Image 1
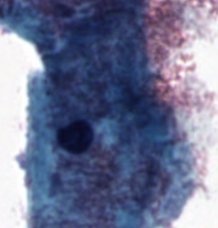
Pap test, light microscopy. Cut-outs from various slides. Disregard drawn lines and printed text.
{"finding": "Gardnerella vaginalis", "category": "organism"}
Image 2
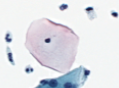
{"finding": "superficial squamous cell(s)", "category": "normal cellular component"}
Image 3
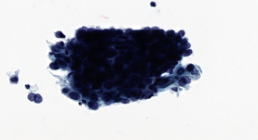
{"finding": "HSIL", "category": "epithelial cell abnormality, squamous"}
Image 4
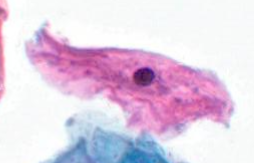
{"finding": "superficial squamous cell(s)", "category": "normal cellular component"}
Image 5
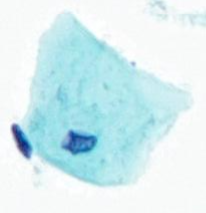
{"finding": "intermediate squamous cell(s)", "category": "normal cellular component"}